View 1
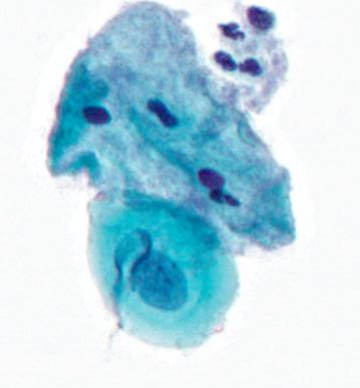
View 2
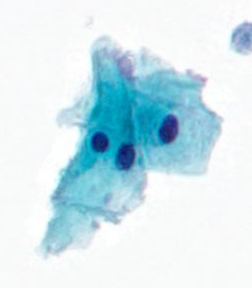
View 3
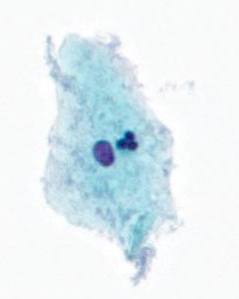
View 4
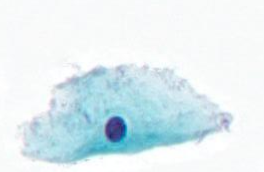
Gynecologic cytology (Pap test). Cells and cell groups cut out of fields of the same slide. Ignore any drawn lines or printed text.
View 1: squamous metaplasia
View 2: intermediate squamous cell(s)
View 3: superficial squamous cell(s)
View 4: intermediate squamous cell(s)